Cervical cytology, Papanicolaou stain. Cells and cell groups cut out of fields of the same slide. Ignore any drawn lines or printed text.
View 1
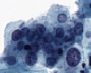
Finding: atypical squamous cells, cannot exclude HSIL (ASC-H)
Category: epithelial cell abnormality, squamous
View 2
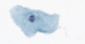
Finding: intermediate squamous cell(s)
Category: normal cellular component
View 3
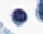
Finding: high-grade squamous intraepithelial lesion (HSIL)
Category: epithelial cell abnormality, squamous
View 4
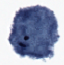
Finding: shift in flora suggestive of bacterial vaginosis
Category: organism
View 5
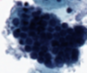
Finding: endometrial cells
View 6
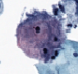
Finding: shift in flora suggestive of bacterial vaginosis
Category: organism